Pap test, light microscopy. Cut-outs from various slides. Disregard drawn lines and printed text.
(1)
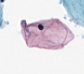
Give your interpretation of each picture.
Superficial squamous cell(s).
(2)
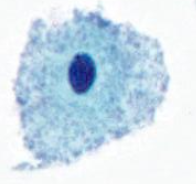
ASC-US.
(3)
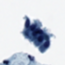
Seen here: tubal metaplasia (category: non-neoplastic finding).
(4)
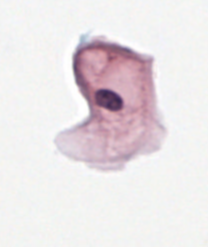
This shows superficial squamous cell(s).